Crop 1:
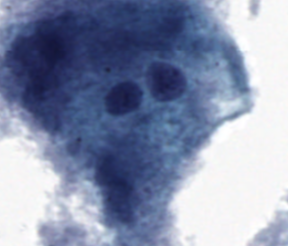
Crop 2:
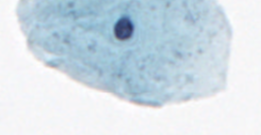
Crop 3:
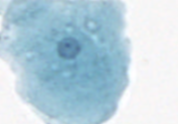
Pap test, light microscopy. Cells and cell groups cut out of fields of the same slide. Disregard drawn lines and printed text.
Crop 1: Gardnerella vaginalis
Crop 2: superficial squamous cell(s)
Crop 3: superficial squamous cell(s)